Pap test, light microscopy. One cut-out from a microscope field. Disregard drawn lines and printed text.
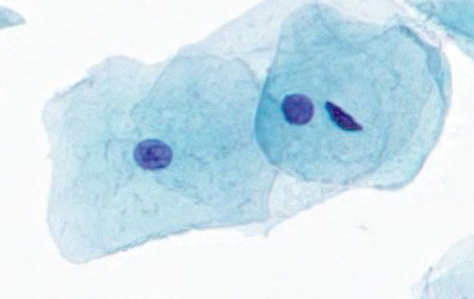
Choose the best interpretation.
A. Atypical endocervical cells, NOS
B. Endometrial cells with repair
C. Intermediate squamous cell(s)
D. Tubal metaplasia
C. Intermediate squamous cell(s)